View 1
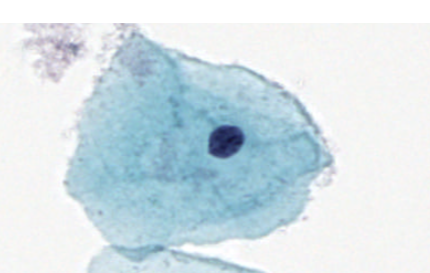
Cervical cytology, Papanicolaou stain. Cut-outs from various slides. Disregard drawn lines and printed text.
{"finding": "intermediate squamous cell(s)", "category": "normal cellular component"}
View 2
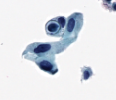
{"finding": "squamous cell carcinoma", "category": "epithelial cell abnormality, squamous"}
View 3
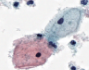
{"finding": "superficial squamous cell(s)", "category": "normal cellular component"}
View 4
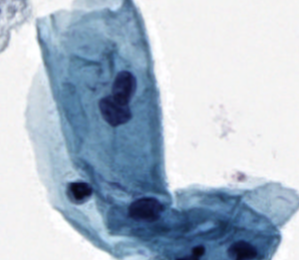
{"finding": "intermediate squamous cell(s)", "category": "normal cellular component"}